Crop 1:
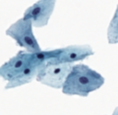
Gynecologic cytology (Pap test).
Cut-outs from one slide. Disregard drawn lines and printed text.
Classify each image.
Intermediate squamous cell(s).
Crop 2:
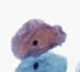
This shows superficial squamous cell(s).
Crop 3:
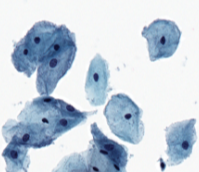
This shows intermediate squamous cell(s).
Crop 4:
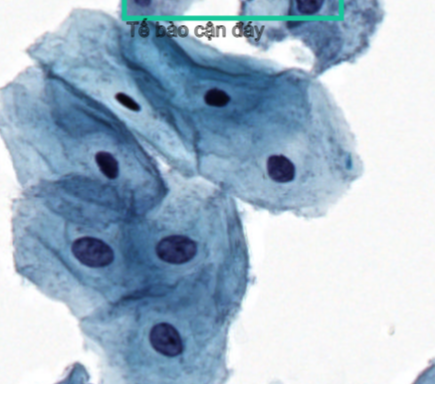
This shows intermediate squamous cell(s).
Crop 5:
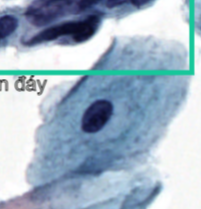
This shows intermediate squamous cell(s).